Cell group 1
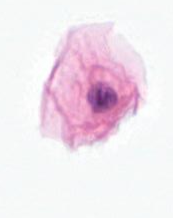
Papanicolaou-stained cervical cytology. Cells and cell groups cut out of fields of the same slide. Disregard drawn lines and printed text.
Finding: keratotic change
Category: non-neoplastic finding
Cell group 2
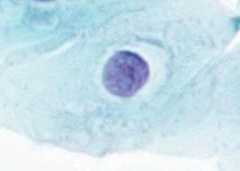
Finding: intermediate squamous cell(s)
Category: normal cellular component
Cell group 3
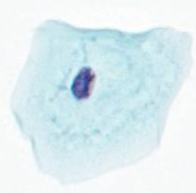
Finding: intermediate squamous cell(s)
Category: normal cellular component